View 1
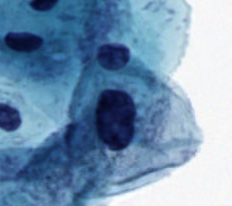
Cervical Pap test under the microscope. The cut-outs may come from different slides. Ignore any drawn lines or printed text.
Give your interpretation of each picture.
This shows squamous cell(s) with repair.
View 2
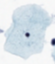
The finding here is superficial squamous cell(s).
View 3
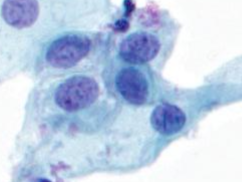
Interpretation: squamous metaplasia.
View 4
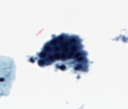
This shows endocervical glandular cell(s).
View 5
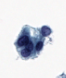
Read as LSIL.
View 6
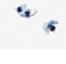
This shows neutrophil(s).